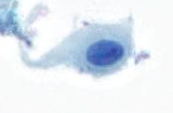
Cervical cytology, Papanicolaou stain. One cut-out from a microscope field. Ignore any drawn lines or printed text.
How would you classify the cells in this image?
The finding here is squamous metaplasia.